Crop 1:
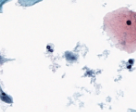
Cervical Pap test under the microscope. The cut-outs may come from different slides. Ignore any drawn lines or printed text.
This shows Trichomonas vaginalis.
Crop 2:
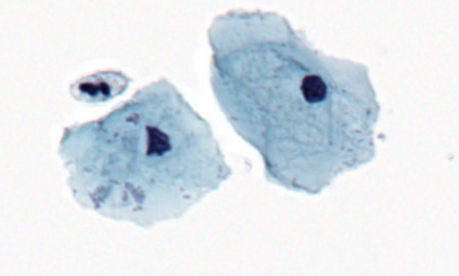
Seen here: superficial squamous cell(s) (category: normal cellular component).
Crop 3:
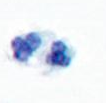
The finding here is neutrophil(s).
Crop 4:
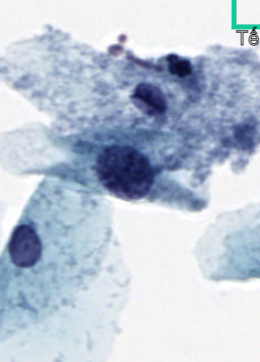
Candida spp.